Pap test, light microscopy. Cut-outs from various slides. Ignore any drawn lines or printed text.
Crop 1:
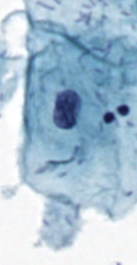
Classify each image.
Interpretation: intermediate squamous cell(s).
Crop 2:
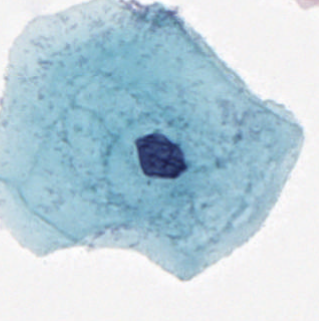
Intermediate squamous cell(s). Category: normal cellular component.
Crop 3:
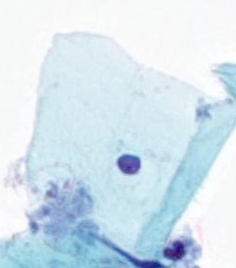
Superficial squamous cell(s).
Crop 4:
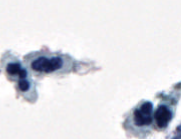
This shows polymorphonuclear neutrophil(s).